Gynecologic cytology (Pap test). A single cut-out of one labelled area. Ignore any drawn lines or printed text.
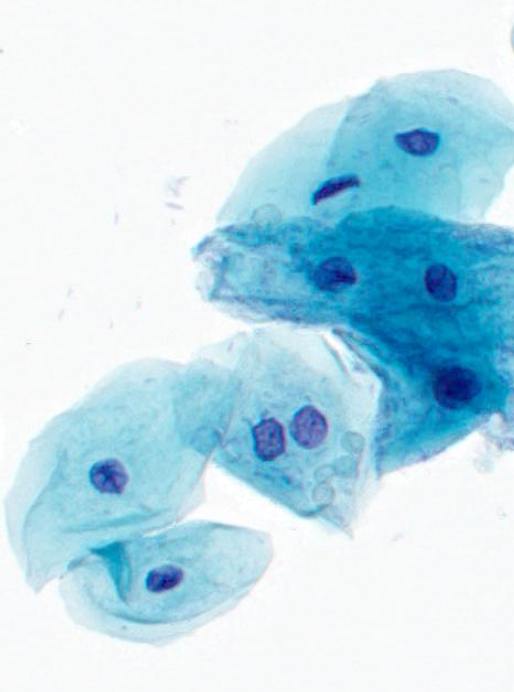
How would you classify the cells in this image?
This shows intermediate squamous cell(s).